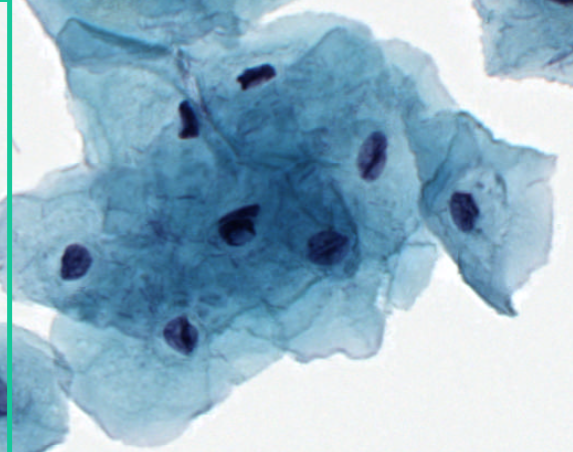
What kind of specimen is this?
Papanicolaou-stained cervical cytology.
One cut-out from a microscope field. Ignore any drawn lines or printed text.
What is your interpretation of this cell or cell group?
This shows intermediate squamous cell(s).